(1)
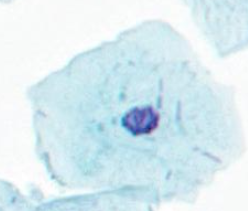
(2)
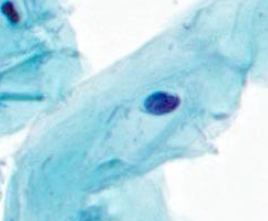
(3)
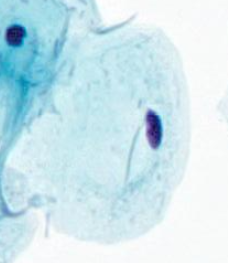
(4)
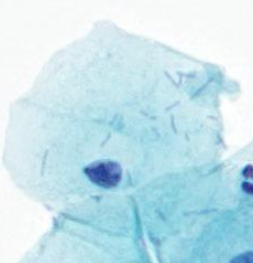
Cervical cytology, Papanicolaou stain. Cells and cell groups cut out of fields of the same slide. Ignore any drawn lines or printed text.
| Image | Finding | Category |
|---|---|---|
| 1 | superficial squamous cell(s) | normal cellular component |
| 2 | superficial squamous cell(s) | normal cellular component |
| 3 | superficial squamous cell(s) | normal cellular component |
| 4 | superficial squamous cell(s) | normal cellular component |